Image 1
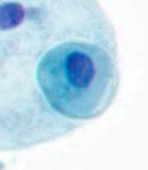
Gynecologic cytology (Pap test).
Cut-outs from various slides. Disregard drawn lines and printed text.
Seen here: squamous metaplasia (category: non-neoplastic finding).
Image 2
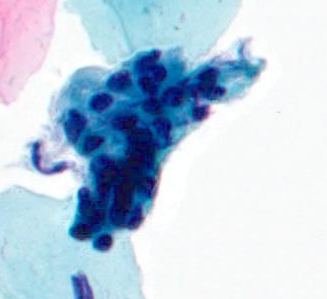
The finding here is endocervical cell(s).
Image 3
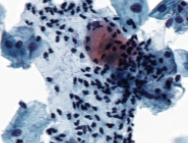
This shows neutrophil(s).
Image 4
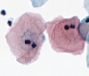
Interpretation: superficial squamous cell(s).
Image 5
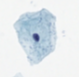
Intermediate squamous cell(s).